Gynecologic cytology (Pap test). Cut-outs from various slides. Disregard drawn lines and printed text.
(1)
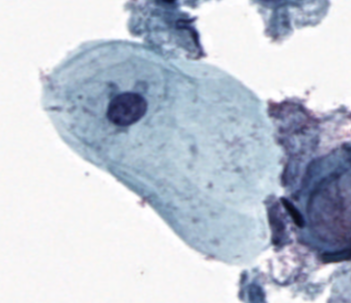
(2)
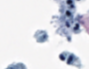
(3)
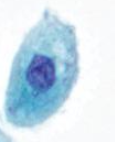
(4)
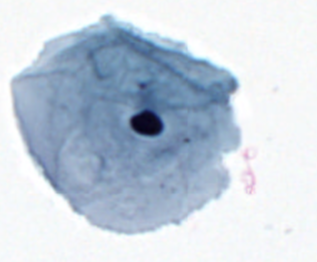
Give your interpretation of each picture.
Image 1: intermediate squamous cell(s)
Image 2: Trichomonas vaginalis
Image 3: squamous metaplasia
Image 4: superficial squamous cell(s)